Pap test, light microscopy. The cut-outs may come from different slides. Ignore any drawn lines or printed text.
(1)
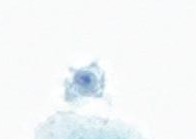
{"finding": "Trichomonas vaginalis", "category": "organism"}
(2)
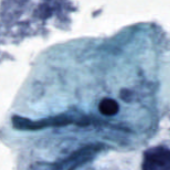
{"finding": "superficial squamous cell(s)", "category": "normal cellular component"}
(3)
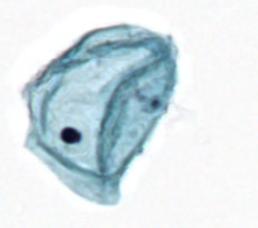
{"finding": "superficial squamous cell(s)", "category": "normal cellular component"}
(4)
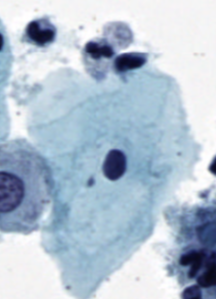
{"finding": "superficial squamous cell(s)", "category": "normal cellular component"}